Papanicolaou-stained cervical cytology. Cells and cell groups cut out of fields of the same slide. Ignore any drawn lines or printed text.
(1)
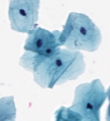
This shows intermediate squamous cell(s).
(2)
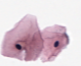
This shows superficial squamous cell(s).
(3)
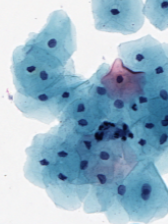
Read as intermediate squamous cell(s).
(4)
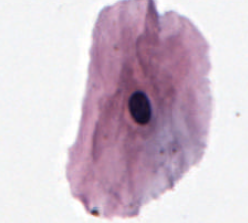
Interpretation: superficial squamous cell(s).
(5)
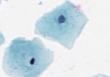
Intermediate squamous cell(s). Category: normal cellular component.